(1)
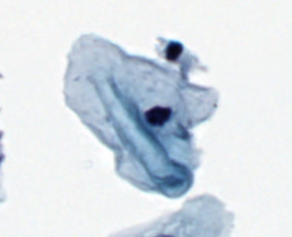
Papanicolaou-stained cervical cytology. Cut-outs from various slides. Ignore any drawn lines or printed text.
Intermediate squamous cell(s).
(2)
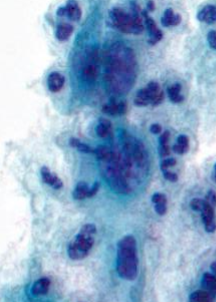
High-grade squamous intraepithelial lesion (HSIL). Category: epithelial cell abnormality, squamous.
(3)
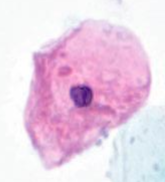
Seen here: superficial squamous cell(s) (category: normal cellular component).